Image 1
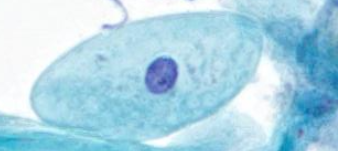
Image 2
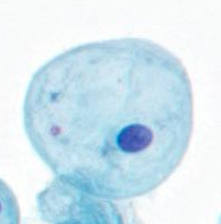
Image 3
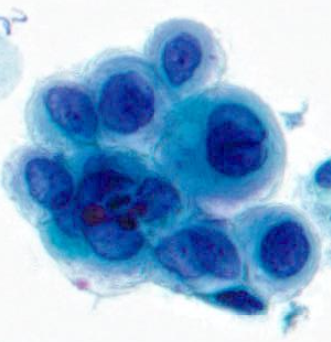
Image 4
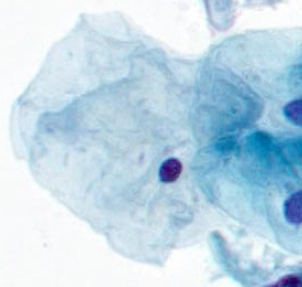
Cervical cytology, Papanicolaou stain.
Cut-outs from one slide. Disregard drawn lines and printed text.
Image 1: intermediate squamous cell(s)
Image 2: intermediate squamous cell(s)
Image 3: HSIL
Image 4: superficial squamous cell(s)